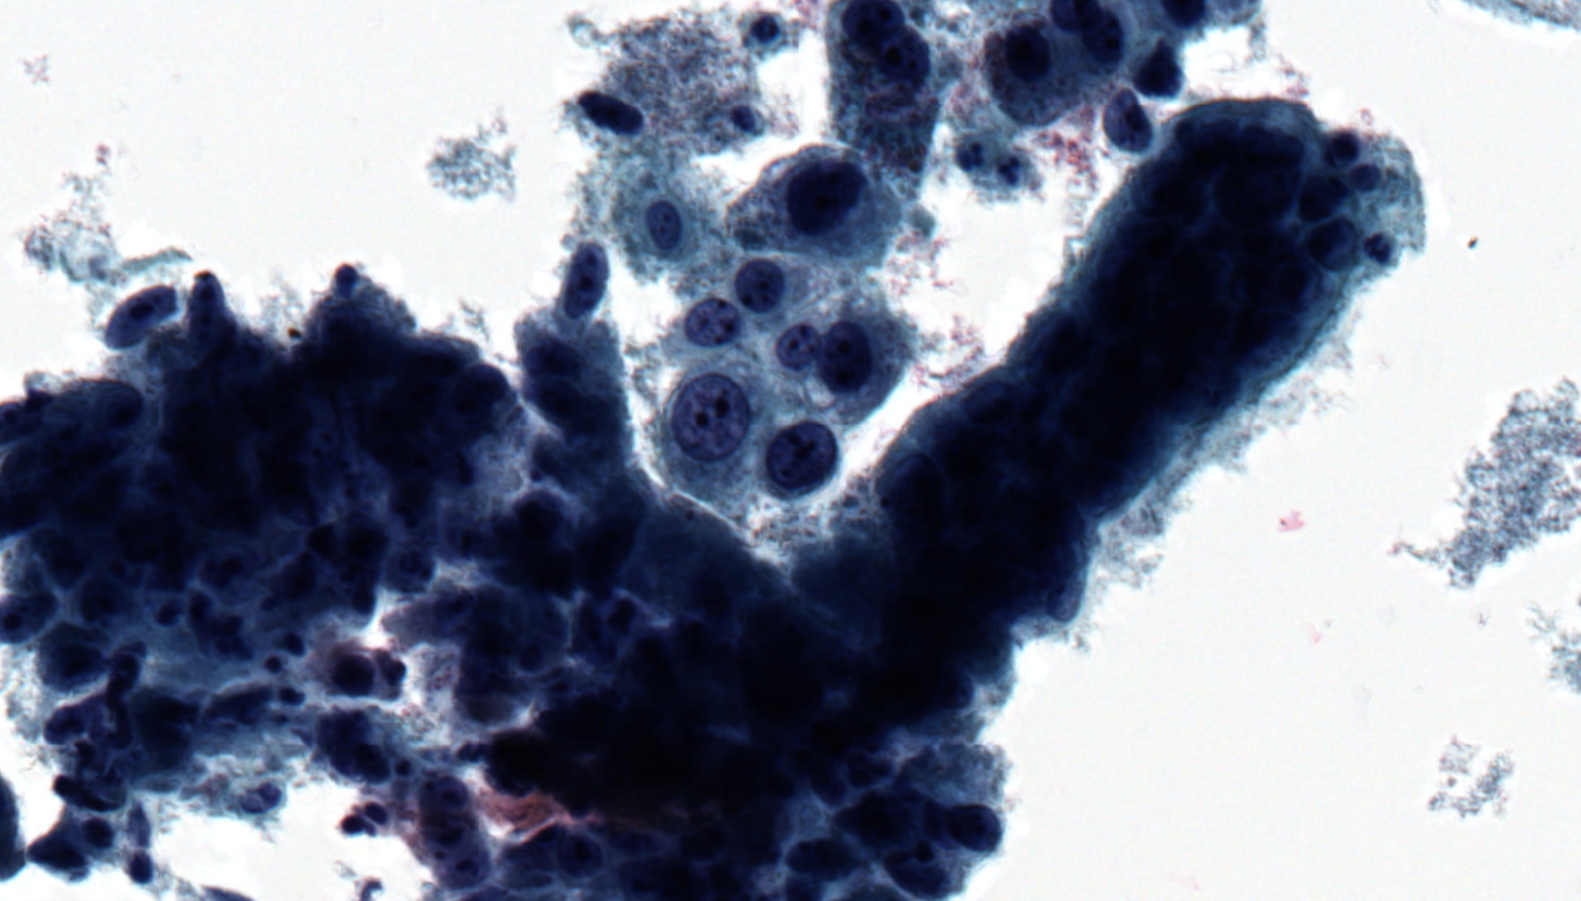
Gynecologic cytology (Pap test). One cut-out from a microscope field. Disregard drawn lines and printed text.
{"finding": "lower uterine segment cells", "category": "normal cellular component"}